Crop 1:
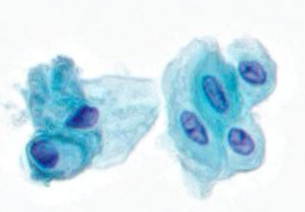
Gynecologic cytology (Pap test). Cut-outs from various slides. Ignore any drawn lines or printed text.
Finding: LSIL
Category: epithelial cell abnormality, squamous
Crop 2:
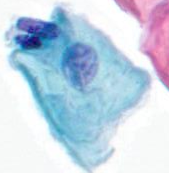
Finding: atypical squamous cells of undetermined significance (ASC-US)
Category: epithelial cell abnormality, squamous
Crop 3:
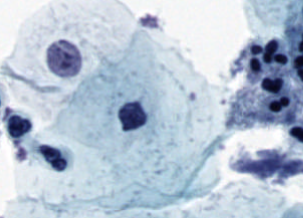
Finding: superficial squamous cell(s)
Category: normal cellular component
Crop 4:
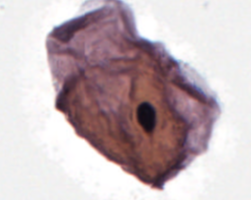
Finding: superficial squamous cell(s)
Category: normal cellular component